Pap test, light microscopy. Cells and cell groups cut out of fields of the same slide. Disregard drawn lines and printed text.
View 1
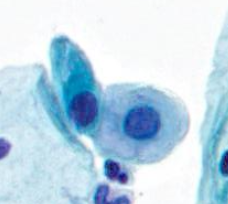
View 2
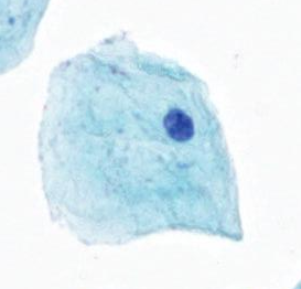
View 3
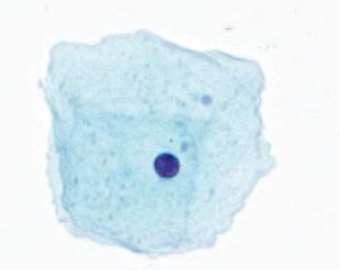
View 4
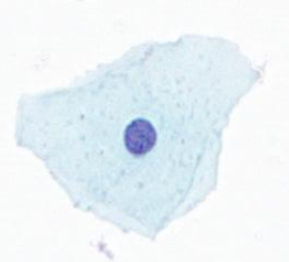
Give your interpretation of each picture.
View 1: squamous metaplasia
View 2: intermediate squamous cell(s)
View 3: superficial squamous cell(s)
View 4: intermediate squamous cell(s)